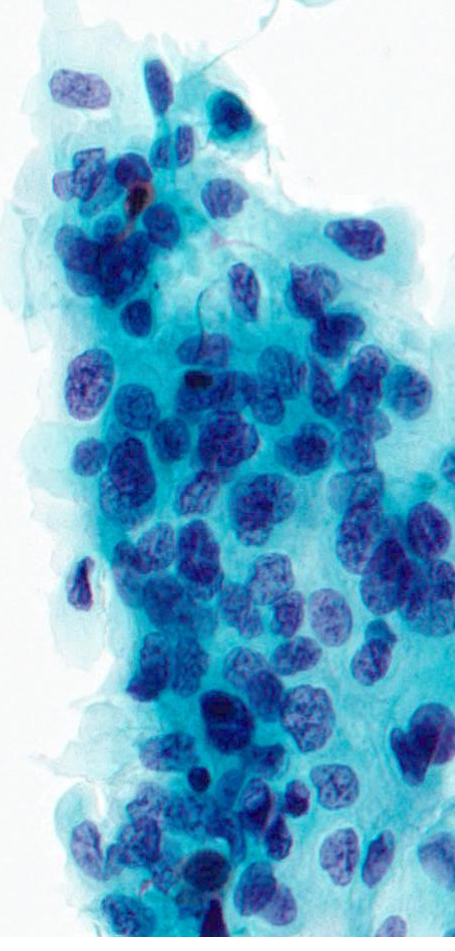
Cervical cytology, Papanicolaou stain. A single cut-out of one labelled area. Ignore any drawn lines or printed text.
Finding: atypical squamous cells, cannot exclude HSIL (ASC-H)
Category: epithelial cell abnormality, squamous